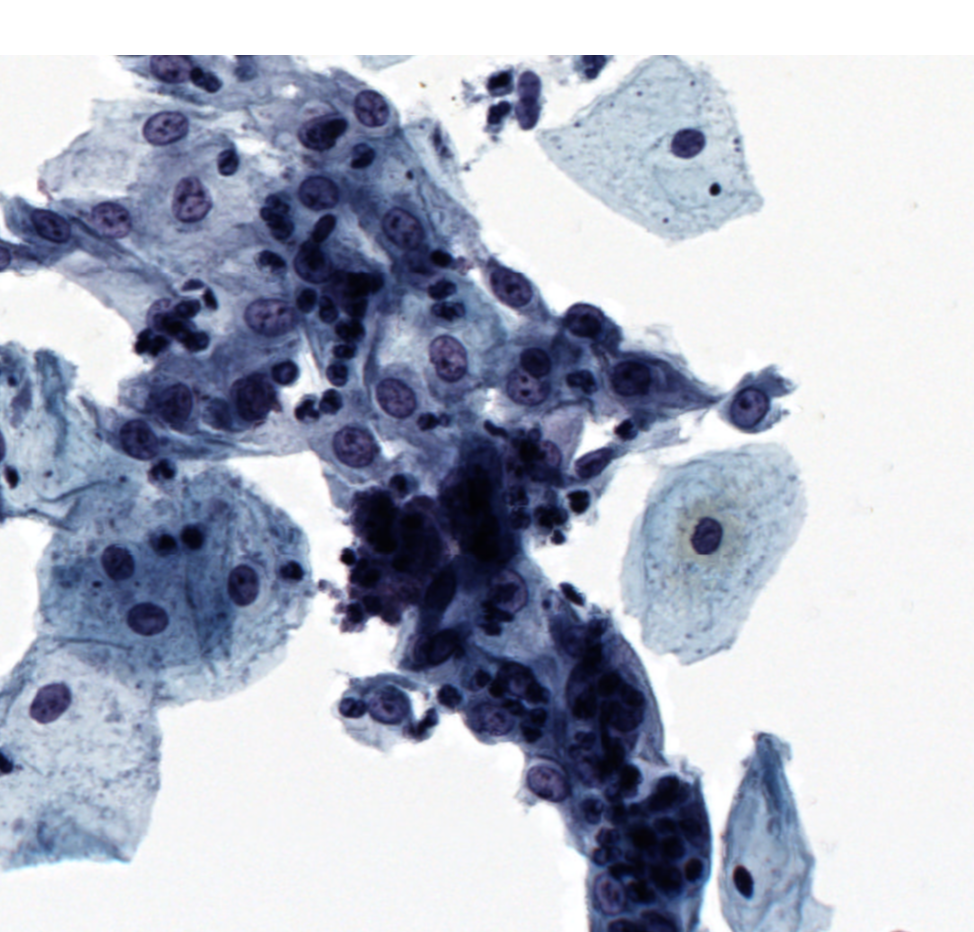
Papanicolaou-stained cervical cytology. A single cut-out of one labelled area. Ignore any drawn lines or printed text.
Finding: squamous cell(s) with repair
Category: non-neoplastic finding